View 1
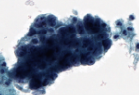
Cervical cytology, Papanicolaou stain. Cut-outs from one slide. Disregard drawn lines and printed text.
{"finding": "HSIL", "category": "epithelial cell abnormality, squamous"}
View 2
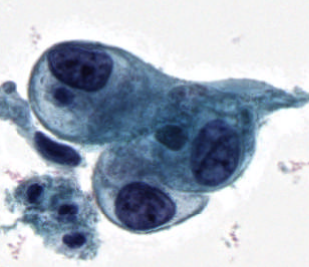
{"finding": "LSIL", "category": "epithelial cell abnormality, squamous"}
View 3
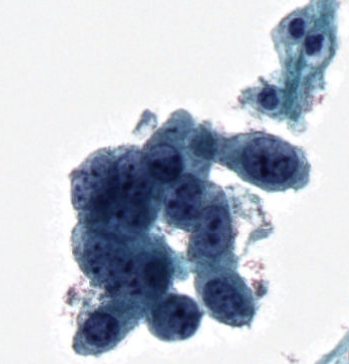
{"finding": "HSIL", "category": "epithelial cell abnormality, squamous"}
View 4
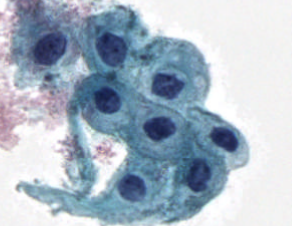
{"finding": "squamous metaplasia", "category": "non-neoplastic finding"}
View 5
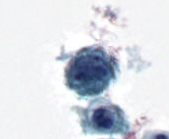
{"finding": "ASC-H", "category": "epithelial cell abnormality, squamous"}